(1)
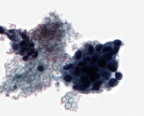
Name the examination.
Cervical cytology, Papanicolaou stain.
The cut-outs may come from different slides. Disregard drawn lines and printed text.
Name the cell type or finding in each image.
Seen here: HSIL (category: epithelial cell abnormality, squamous).
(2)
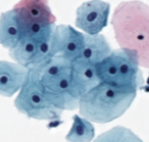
Intermediate squamous cell(s).
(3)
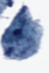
Gardnerella vaginalis (shift in flora suggestive of bacterial vaginosis). Category: organism.
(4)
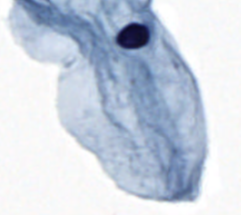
Interpretation: superficial squamous cell(s).
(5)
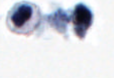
Interpretation: polymorphonuclear neutrophil(s).